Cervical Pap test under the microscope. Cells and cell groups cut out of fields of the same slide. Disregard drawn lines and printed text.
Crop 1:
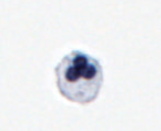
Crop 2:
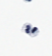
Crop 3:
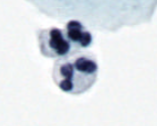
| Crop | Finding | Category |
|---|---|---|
| 1 | polymorphonuclear neutrophil(s) | - |
| 2 | polymorphonuclear neutrophil(s) | - |
| 3 | polymorphonuclear neutrophil(s) | - |